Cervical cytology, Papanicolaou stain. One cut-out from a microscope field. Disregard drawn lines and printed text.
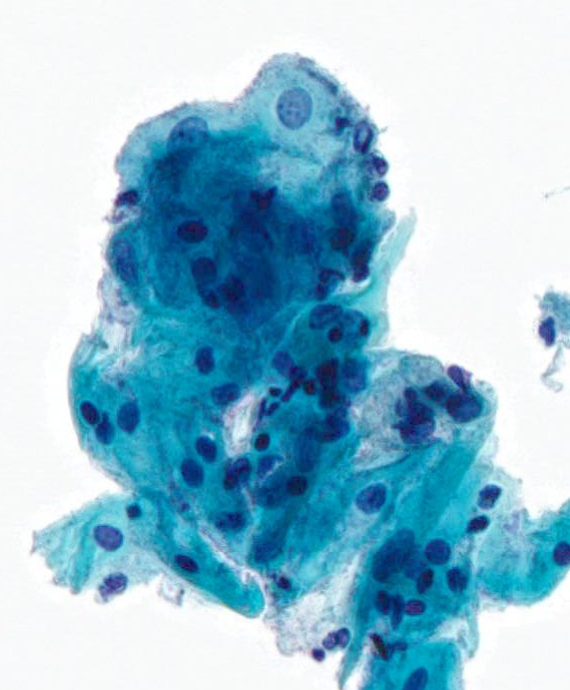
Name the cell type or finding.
Interpretation: intermediate squamous cell(s).